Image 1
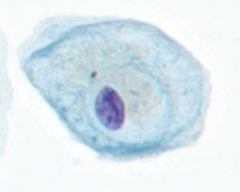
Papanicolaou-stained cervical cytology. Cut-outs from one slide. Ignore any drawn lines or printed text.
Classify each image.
This shows intermediate squamous cell(s).
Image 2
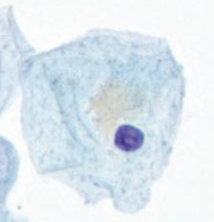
Seen here: intermediate squamous cell(s) (category: normal cellular component).
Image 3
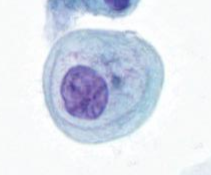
Low-grade squamous intraepithelial lesion (LSIL). Category: epithelial cell abnormality, squamous.
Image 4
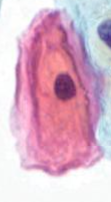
Seen here: superficial squamous cell(s) (category: normal cellular component).
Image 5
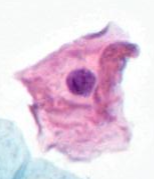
Keratotic change. Category: non-neoplastic finding.
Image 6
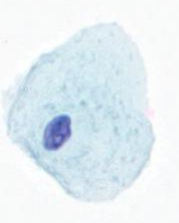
Read as intermediate squamous cell(s).